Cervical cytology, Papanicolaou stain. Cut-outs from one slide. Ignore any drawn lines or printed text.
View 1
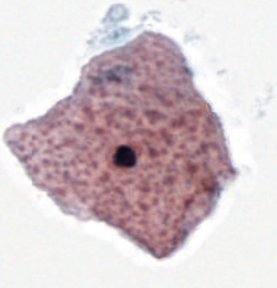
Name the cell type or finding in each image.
Superficial squamous cell(s). Category: normal cellular component.
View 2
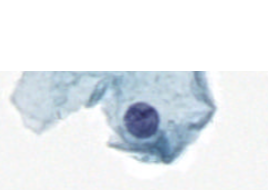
This shows intermediate squamous cell(s).
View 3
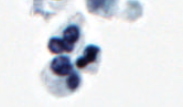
Interpretation: neutrophil(s).
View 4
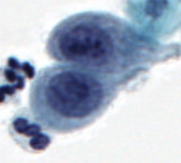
Read as squamous metaplasia.
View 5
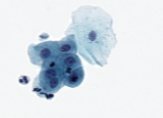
Seen here: squamous metaplasia (category: non-neoplastic finding).